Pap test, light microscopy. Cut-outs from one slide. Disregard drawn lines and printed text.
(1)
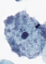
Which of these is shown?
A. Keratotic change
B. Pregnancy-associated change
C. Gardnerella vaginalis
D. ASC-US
C. Gardnerella vaginalis
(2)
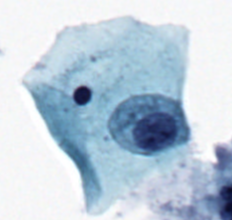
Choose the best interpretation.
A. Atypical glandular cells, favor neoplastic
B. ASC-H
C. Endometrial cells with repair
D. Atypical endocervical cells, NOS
B. ASC-H